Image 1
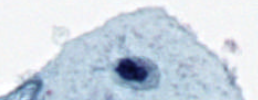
Cervical cytology, Papanicolaou stain.
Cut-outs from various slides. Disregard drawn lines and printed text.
Finding: polymorphonuclear neutrophil(s)
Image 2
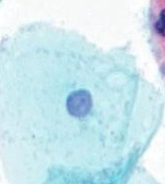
Finding: intermediate squamous cell(s)
Category: normal cellular component